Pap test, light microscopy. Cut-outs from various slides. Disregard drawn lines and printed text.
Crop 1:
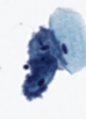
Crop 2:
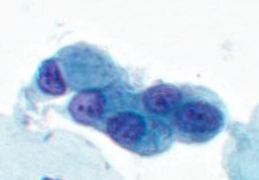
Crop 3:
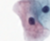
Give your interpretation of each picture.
Crop 1: Gardnerella vaginalis (shift in flora suggestive of bacterial vaginosis)
Crop 2: endocervical cell(s)
Crop 3: superficial squamous cell(s)